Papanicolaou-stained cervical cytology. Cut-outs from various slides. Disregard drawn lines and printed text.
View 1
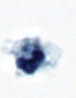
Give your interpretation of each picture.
Interpretation: neutrophil(s).
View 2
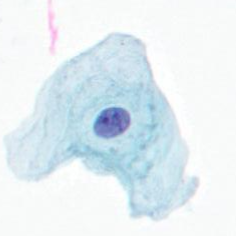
Read as intermediate squamous cell(s).
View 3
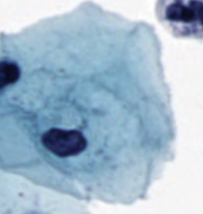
This shows superficial squamous cell(s).
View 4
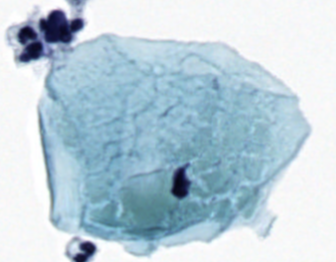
Superficial squamous cell(s).
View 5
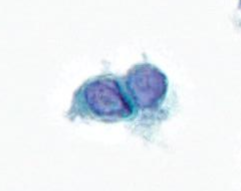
Interpretation: basal cell(s).
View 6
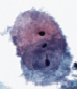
Seen here: Gardnerella vaginalis (shift in flora suggestive of bacterial vaginosis) (category: organism).
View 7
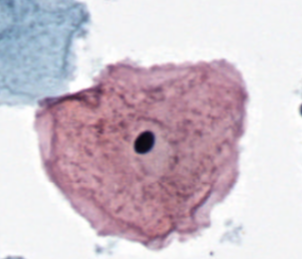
Seen here: superficial squamous cell(s) (category: normal cellular component).
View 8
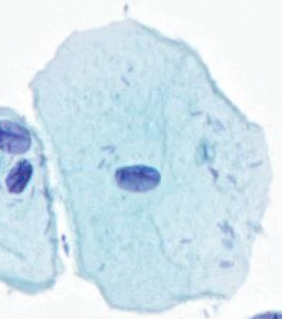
The finding here is intermediate squamous cell(s).